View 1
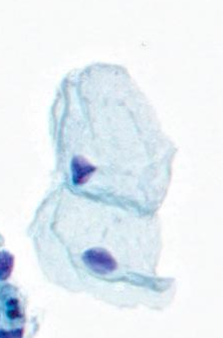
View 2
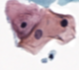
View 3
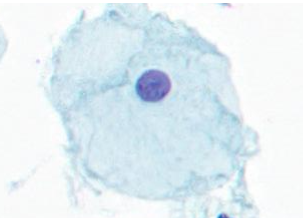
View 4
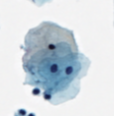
Papanicolaou-stained cervical cytology.
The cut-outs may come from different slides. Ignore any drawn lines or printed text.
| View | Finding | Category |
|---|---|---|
| 1 | superficial squamous cell(s) | normal cellular component |
| 2 | ASC-US | epithelial cell abnormality, squamous |
| 3 | intermediate squamous cell(s) | normal cellular component |
| 4 | intermediate squamous cell(s) | normal cellular component |